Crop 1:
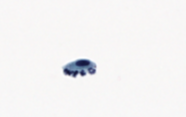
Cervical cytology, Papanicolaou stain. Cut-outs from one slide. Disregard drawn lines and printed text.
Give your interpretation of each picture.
Seen here: LSIL (category: epithelial cell abnormality, squamous).
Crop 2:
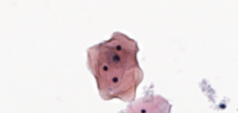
Seen here: keratotic change (category: non-neoplastic finding).
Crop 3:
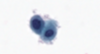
This shows high-grade squamous intraepithelial lesion (HSIL).
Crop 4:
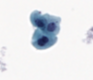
The finding here is LSIL.
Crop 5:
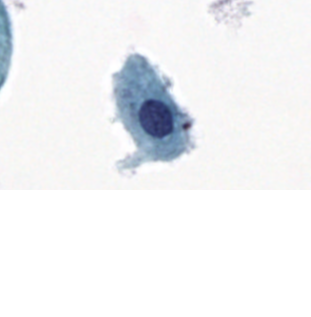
Seen here: ASC-US (category: epithelial cell abnormality, squamous).
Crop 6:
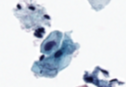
Interpretation: LSIL.